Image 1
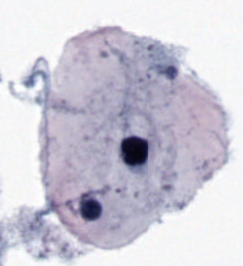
Papanicolaou-stained cervical cytology.
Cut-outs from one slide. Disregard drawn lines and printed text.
{"finding": "superficial squamous cell(s)", "category": "normal cellular component"}
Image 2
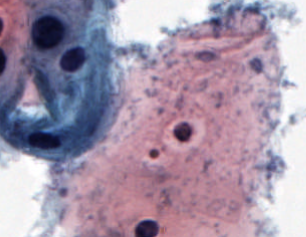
{"finding": "squamous cell(s) with a perinuclear halo"}